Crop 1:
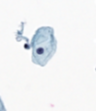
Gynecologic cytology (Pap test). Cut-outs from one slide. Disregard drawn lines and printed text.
The finding here is intermediate squamous cell(s).
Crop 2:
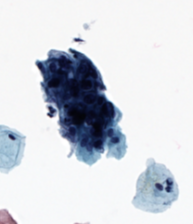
The finding here is low-grade squamous intraepithelial lesion (LSIL).
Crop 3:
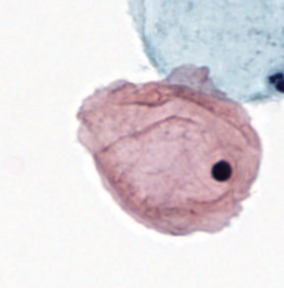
The finding here is superficial squamous cell(s).
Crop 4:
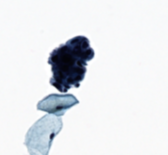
Low-grade squamous intraepithelial lesion (LSIL). Category: epithelial cell abnormality, squamous.
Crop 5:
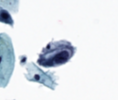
This shows low-grade squamous intraepithelial lesion (LSIL).